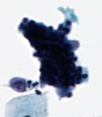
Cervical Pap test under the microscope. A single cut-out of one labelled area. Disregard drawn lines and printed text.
Finding: endocervical glandular cell(s)
Category: normal cellular component